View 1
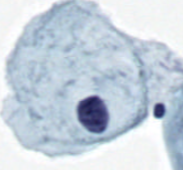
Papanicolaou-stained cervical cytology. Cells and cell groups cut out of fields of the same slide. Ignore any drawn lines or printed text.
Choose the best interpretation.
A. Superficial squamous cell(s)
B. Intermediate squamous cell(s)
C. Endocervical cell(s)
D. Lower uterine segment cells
B. Intermediate squamous cell(s)
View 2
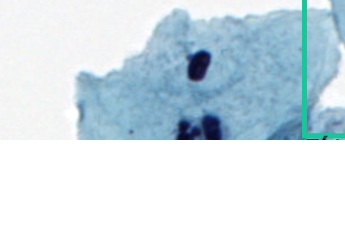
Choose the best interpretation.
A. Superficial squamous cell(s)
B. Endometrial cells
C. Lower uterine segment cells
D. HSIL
A. Superficial squamous cell(s)
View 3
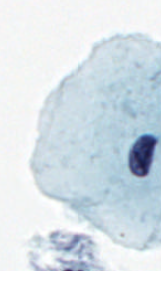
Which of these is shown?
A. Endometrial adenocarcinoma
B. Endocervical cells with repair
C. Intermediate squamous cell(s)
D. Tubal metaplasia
C. Intermediate squamous cell(s)